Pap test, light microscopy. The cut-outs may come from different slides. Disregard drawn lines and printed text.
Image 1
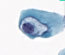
Finding: low-grade squamous intraepithelial lesion (LSIL)
Category: epithelial cell abnormality, squamous
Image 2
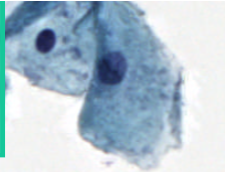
Finding: intermediate squamous cell(s)
Category: normal cellular component
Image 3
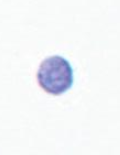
Finding: lymphocyte(s)
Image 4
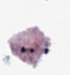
Finding: superficial squamous cell(s)
Category: normal cellular component
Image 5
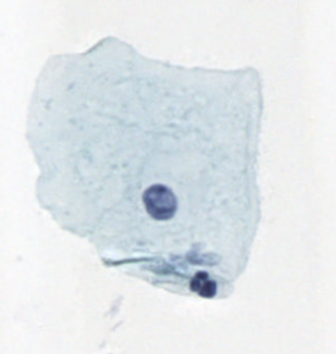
Finding: intermediate squamous cell(s)
Category: normal cellular component